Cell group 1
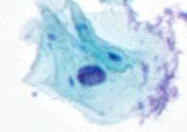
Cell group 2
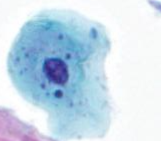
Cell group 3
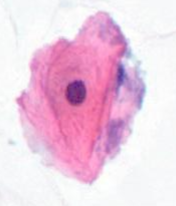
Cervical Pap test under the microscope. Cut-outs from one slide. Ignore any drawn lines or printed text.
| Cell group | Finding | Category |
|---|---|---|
| 1 | intermediate squamous cell(s) | normal cellular component |
| 2 | intermediate squamous cell(s) | normal cellular component |
| 3 | superficial squamous cell(s) | normal cellular component |